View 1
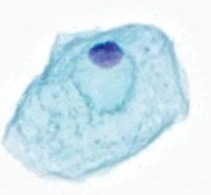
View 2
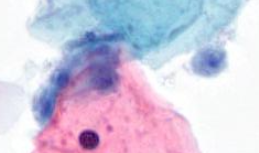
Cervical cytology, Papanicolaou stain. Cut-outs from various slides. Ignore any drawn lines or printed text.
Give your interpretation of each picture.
View 1: intermediate squamous cell(s)
View 2: Trichomonas vaginalis